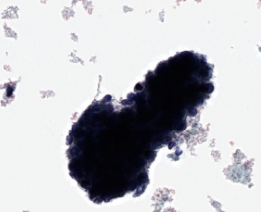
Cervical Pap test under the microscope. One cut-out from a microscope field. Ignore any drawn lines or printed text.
{"finding": "HSIL", "category": "epithelial cell abnormality, squamous"}